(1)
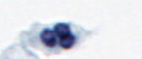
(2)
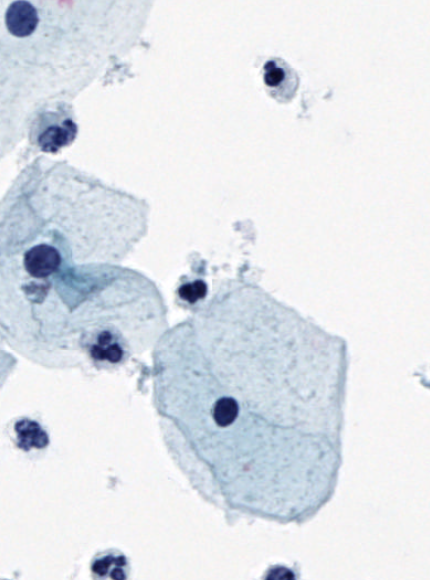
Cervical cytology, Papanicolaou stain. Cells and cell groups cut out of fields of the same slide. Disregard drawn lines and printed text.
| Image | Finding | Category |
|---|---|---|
| 1 | polymorphonuclear neutrophil(s) | - |
| 2 | intermediate squamous cell(s) | normal cellular component |